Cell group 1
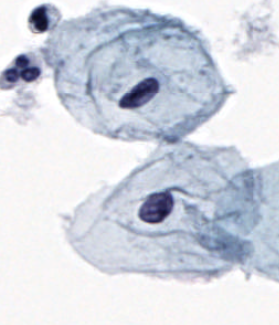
Gynecologic cytology (Pap test).
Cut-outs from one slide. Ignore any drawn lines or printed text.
Seen here: intermediate squamous cell(s) (category: normal cellular component).
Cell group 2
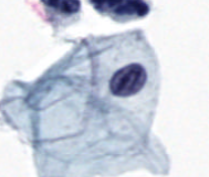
Intermediate squamous cell(s). Category: normal cellular component.